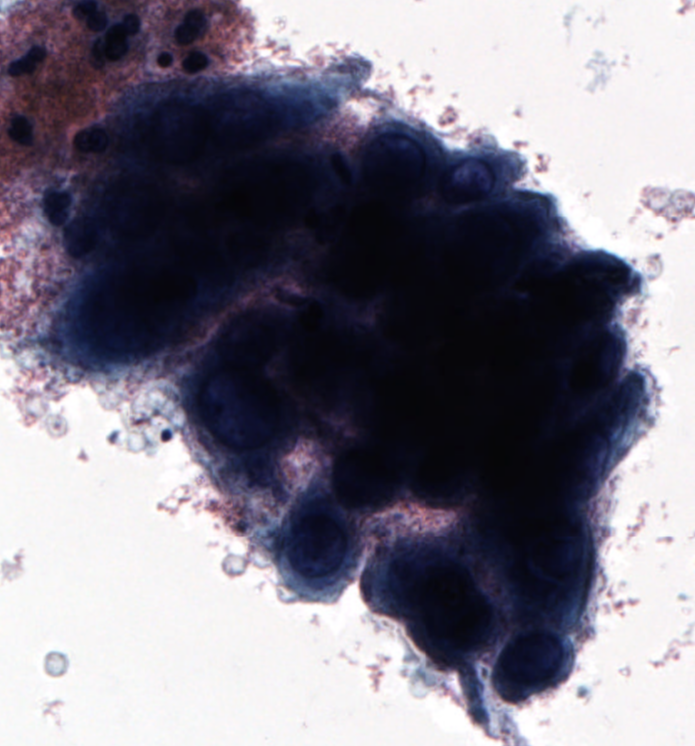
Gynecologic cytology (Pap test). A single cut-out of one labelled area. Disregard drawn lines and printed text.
{"finding": "HSV-infected cell(s)", "category": "organism"}